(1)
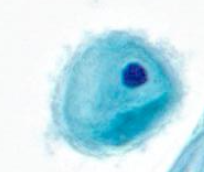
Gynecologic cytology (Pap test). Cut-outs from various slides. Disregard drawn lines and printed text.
{"finding": "intermediate squamous cell(s)", "category": "normal cellular component"}
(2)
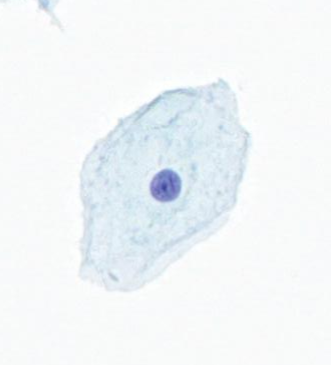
{"finding": "intermediate squamous cell(s)", "category": "normal cellular component"}